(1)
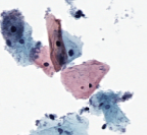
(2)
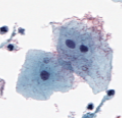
Cervical Pap test under the microscope.
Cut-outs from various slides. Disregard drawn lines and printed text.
Image 1: Gardnerella vaginalis
Image 2: intermediate squamous cell(s)